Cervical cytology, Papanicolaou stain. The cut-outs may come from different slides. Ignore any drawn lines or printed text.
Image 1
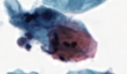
Shift in flora suggestive of bacterial vaginosis. Category: organism.
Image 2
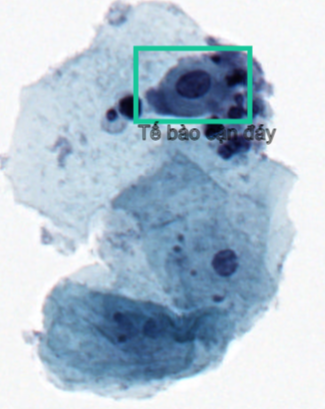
Interpretation: parabasal cell(s).
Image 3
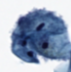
Seen here: shift in flora suggestive of bacterial vaginosis (category: organism).
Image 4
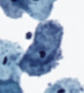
The finding here is shift in flora suggestive of bacterial vaginosis.
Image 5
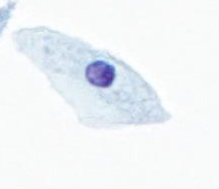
The finding here is intermediate squamous cell(s).